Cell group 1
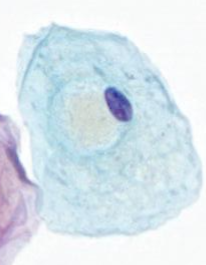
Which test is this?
Gynecologic cytology (Pap test).
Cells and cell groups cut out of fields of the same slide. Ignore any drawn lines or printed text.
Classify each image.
The finding here is superficial squamous cell(s).
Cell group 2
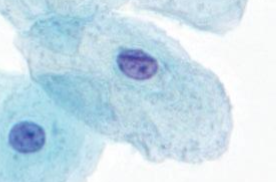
Read as intermediate squamous cell(s).
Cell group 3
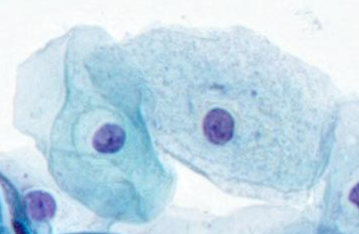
The finding here is intermediate squamous cell(s).